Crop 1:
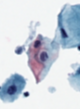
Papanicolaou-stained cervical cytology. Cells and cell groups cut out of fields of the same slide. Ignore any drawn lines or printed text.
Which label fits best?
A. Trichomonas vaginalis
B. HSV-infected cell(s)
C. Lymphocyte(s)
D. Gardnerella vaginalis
A. Trichomonas vaginalis
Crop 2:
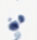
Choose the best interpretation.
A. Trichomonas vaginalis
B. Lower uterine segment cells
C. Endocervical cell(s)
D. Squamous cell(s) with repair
A. Trichomonas vaginalis